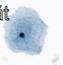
Papanicolaou-stained cervical cytology.
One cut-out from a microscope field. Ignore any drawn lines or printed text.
The finding here is superficial squamous cell(s).